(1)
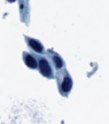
Cervical Pap test under the microscope.
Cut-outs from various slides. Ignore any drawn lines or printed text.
Finding: HSIL
Category: epithelial cell abnormality, squamous
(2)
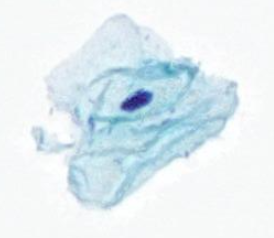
Finding: superficial squamous cell(s)
Category: normal cellular component
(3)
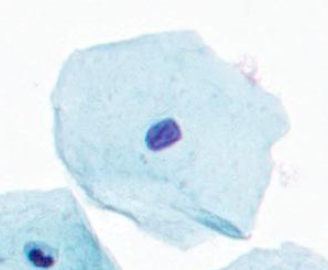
Finding: intermediate squamous cell(s)
Category: normal cellular component
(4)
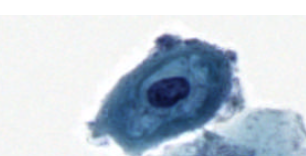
Finding: squamous metaplasia
Category: non-neoplastic finding